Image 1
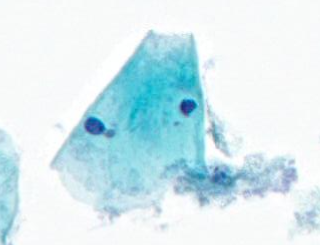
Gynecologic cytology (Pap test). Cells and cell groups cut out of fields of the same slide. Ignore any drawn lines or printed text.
Finding: intermediate squamous cell(s)
Category: normal cellular component
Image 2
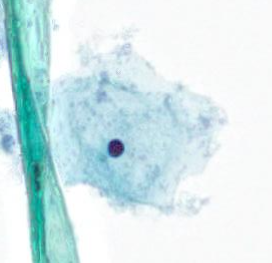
Finding: superficial squamous cell(s)
Category: normal cellular component